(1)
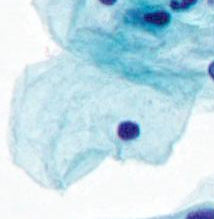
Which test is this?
Cervical Pap test under the microscope.
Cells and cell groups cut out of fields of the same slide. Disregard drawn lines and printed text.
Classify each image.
Interpretation: superficial squamous cell(s).
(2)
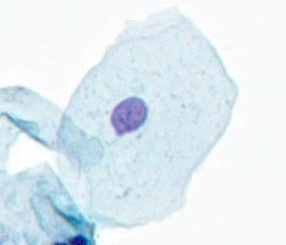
Read as intermediate squamous cell(s).
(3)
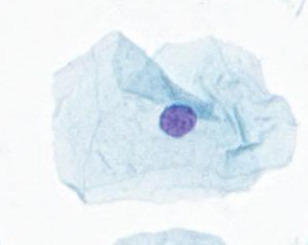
Intermediate squamous cell(s).
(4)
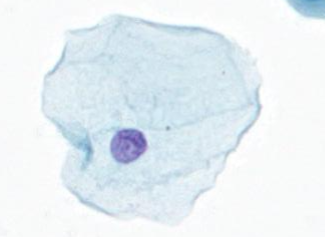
Intermediate squamous cell(s). Category: normal cellular component.
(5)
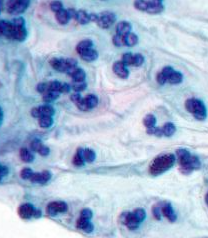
Interpretation: polymorphonuclear neutrophil(s).
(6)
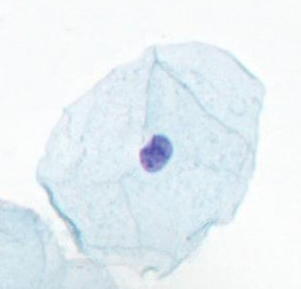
The finding here is intermediate squamous cell(s).